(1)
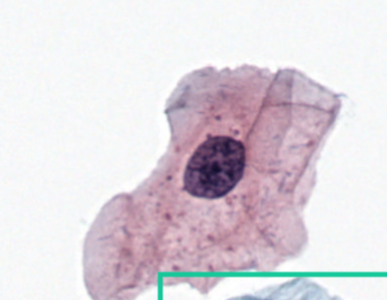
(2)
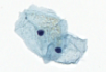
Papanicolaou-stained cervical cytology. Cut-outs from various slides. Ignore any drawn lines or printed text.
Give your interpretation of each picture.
Image 1: low-grade squamous intraepithelial lesion (LSIL)
Image 2: superficial squamous cell(s)